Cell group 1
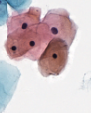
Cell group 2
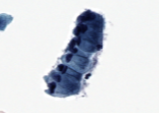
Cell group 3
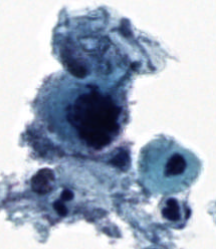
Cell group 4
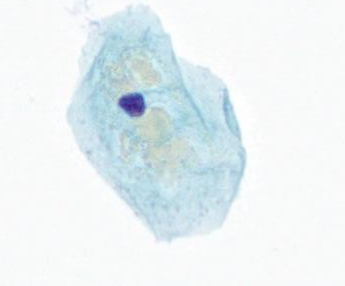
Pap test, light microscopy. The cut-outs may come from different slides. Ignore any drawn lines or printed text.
Cell group 1: superficial squamous cell(s)
Cell group 2: endocervical glandular cell(s)
Cell group 3: high-grade squamous intraepithelial lesion (HSIL)
Cell group 4: intermediate squamous cell(s)